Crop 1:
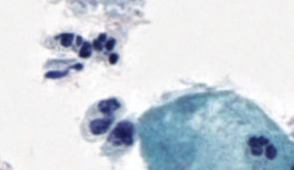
Gynecologic cytology (Pap test).
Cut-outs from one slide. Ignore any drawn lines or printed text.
Finding: polymorphonuclear neutrophil(s)
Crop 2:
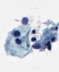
Finding: intermediate squamous cell(s)
Category: normal cellular component
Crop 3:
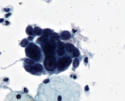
Finding: adenocarcinoma, NOS
Category: epithelial cell abnormality, glandular
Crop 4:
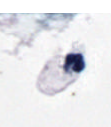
Finding: polymorphonuclear neutrophil(s)
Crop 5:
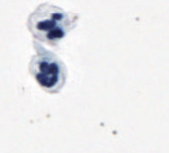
Finding: polymorphonuclear neutrophil(s)
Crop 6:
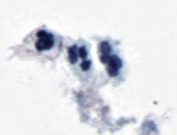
Finding: polymorphonuclear neutrophil(s)
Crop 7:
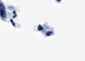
Finding: polymorphonuclear neutrophil(s)
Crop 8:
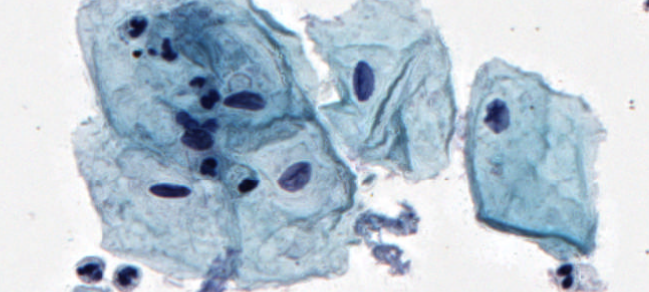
Finding: intermediate squamous cell(s)
Category: normal cellular component